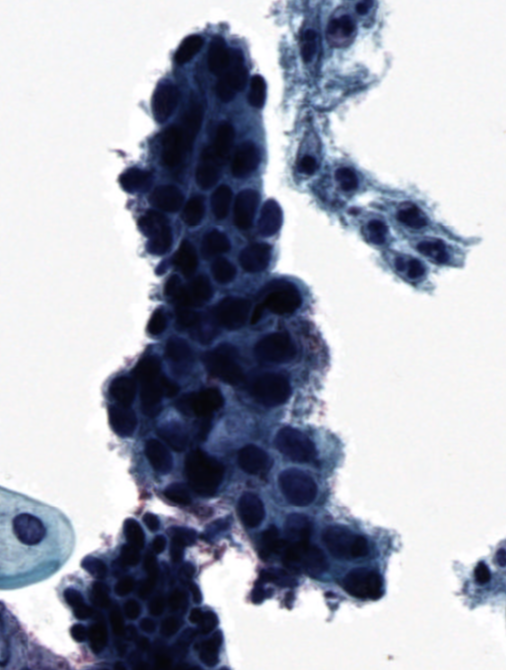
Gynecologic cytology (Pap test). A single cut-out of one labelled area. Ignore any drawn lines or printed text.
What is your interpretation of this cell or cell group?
Read as endocervical glandular cell(s).